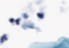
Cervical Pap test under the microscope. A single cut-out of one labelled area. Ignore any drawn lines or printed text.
The finding here is Trichomonas vaginalis.